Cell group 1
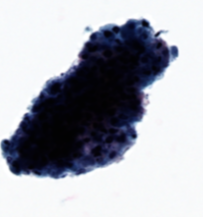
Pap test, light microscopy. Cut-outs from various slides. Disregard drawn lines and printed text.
Seen here: endocervical glandular cell(s) (category: normal cellular component).
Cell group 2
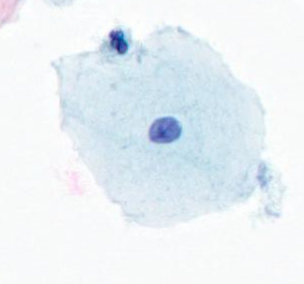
This shows intermediate squamous cell(s).
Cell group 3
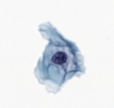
Interpretation: low-grade squamous intraepithelial lesion (LSIL).
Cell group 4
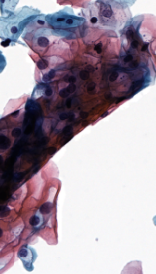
The finding here is low-grade squamous intraepithelial lesion (LSIL).
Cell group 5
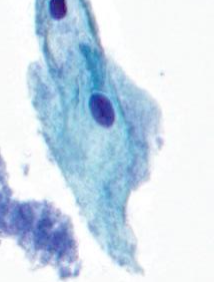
Read as intermediate squamous cell(s).
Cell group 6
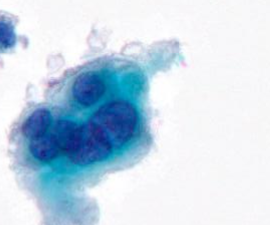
Interpretation: high-grade squamous intraepithelial lesion (HSIL).
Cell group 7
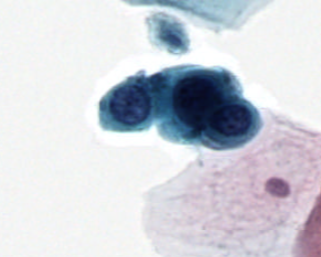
Interpretation: squamous metaplasia.
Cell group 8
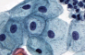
Seen here: low-grade squamous intraepithelial lesion (LSIL) (category: epithelial cell abnormality, squamous).